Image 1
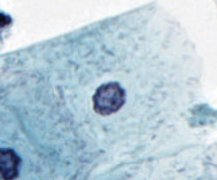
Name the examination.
Gynecologic cytology (Pap test).
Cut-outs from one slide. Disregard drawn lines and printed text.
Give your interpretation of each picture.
Interpretation: intermediate squamous cell(s).
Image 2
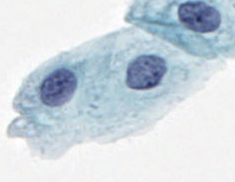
Intermediate squamous cell(s). Category: normal cellular component.
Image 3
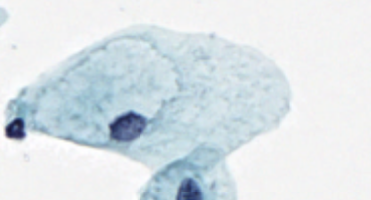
Intermediate squamous cell(s). Category: normal cellular component.
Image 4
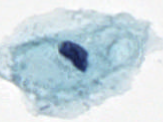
This shows intermediate squamous cell(s).
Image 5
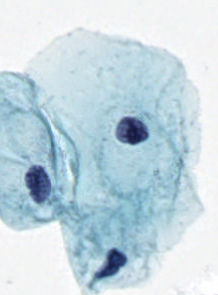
Read as intermediate squamous cell(s).
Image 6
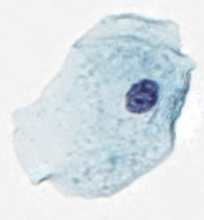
This shows intermediate squamous cell(s).
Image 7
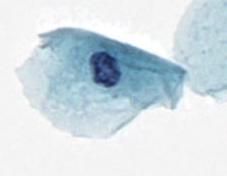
Intermediate squamous cell(s).
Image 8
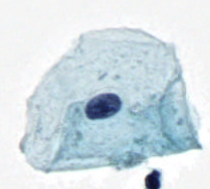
Read as intermediate squamous cell(s).